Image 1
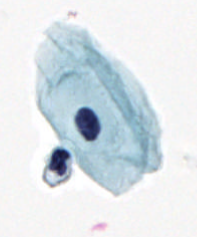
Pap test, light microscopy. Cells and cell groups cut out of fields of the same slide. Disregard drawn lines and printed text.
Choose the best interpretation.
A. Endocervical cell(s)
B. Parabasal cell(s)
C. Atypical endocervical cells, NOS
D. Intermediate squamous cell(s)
D. Intermediate squamous cell(s)
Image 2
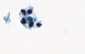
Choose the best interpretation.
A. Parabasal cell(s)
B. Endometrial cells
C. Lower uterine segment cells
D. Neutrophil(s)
D. Neutrophil(s)
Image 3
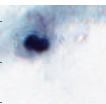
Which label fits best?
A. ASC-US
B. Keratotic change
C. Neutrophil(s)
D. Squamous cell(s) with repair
C. Neutrophil(s)